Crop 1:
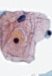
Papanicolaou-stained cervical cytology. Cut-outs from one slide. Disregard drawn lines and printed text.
Interpretation: superficial squamous cell(s).
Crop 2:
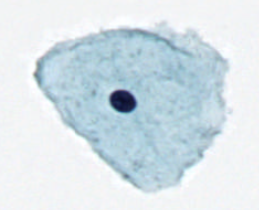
This shows intermediate squamous cell(s).
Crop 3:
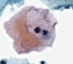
This shows superficial squamous cell(s).
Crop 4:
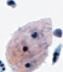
Superficial squamous cell(s). Category: normal cellular component.
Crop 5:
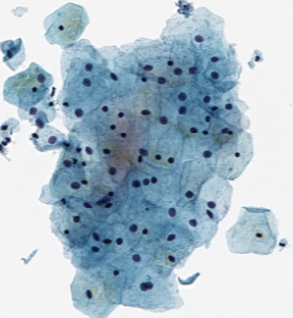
The finding here is intermediate squamous cell(s).